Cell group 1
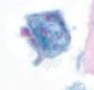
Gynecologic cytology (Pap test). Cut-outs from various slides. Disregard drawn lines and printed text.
Interpretation: Trichomonas vaginalis.
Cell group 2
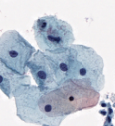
Seen here: intermediate squamous cell(s) (category: normal cellular component).
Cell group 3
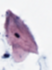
Superficial squamous cell(s). Category: normal cellular component.
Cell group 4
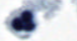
This shows neutrophil(s).
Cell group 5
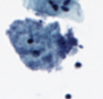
Gardnerella vaginalis. Category: organism.